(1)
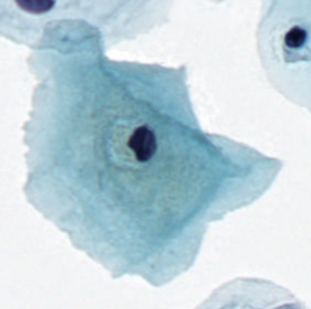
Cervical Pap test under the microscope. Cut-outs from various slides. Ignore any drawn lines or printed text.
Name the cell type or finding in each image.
Superficial squamous cell(s).
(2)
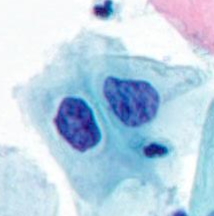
Interpretation: low-grade squamous intraepithelial lesion (LSIL).
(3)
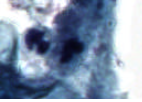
This shows neutrophil(s).
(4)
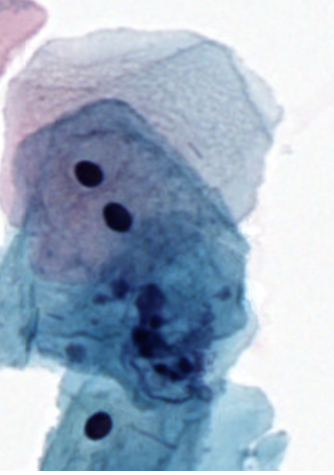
This shows superficial squamous cell(s).